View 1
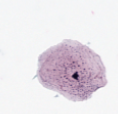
Pap test, light microscopy.
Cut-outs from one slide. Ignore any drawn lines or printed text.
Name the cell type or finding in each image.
Read as superficial squamous cell(s).
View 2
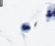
The finding here is polymorphonuclear neutrophil(s).
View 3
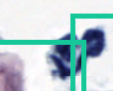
Interpretation: polymorphonuclear neutrophil(s).
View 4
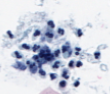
Read as polymorphonuclear neutrophil(s).
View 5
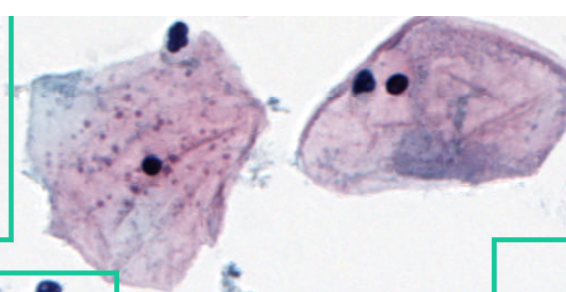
The finding here is superficial squamous cell(s).